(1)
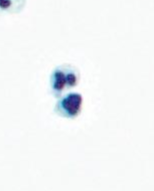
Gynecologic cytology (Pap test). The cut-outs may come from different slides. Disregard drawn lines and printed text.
The finding here is neutrophil(s).
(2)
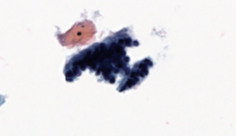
Read as endocervical cell(s).
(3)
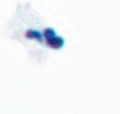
Neutrophil(s).
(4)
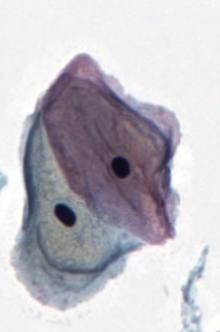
The finding here is superficial squamous cell(s).
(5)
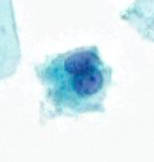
The finding here is endocervical cell(s).
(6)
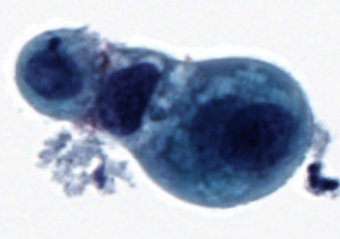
The finding here is ASC-H.